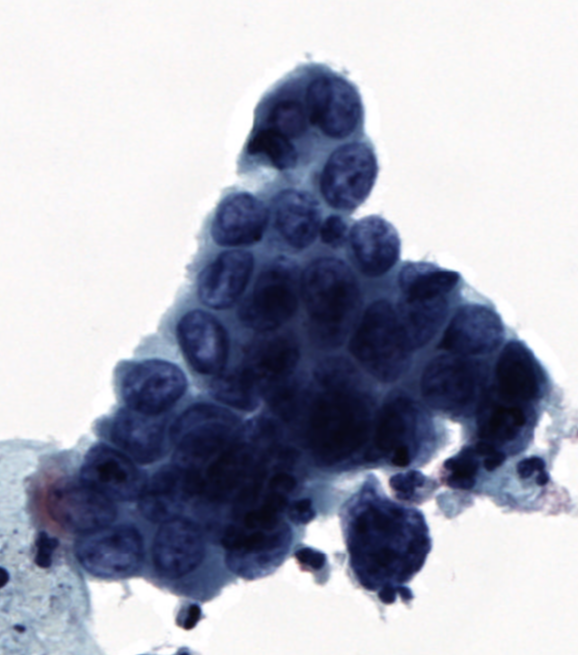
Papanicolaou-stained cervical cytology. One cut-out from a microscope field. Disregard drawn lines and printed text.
Read as high-grade squamous intraepithelial lesion (HSIL).